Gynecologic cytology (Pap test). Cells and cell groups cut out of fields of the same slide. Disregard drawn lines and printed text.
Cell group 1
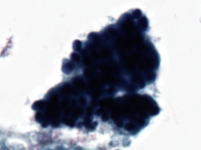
{"finding": "endocervical cell(s)", "category": "normal cellular component"}
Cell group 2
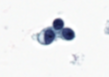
{"finding": "endocervical cell(s)", "category": "normal cellular component"}
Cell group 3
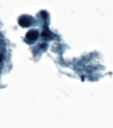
{"finding": "atypical endocervical cells, NOS", "category": "epithelial cell abnormality, glandular"}
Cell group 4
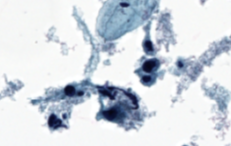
{"finding": "atypical endocervical cells, NOS", "category": "epithelial cell abnormality, glandular"}
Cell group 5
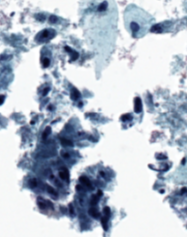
{"finding": "atypical glandular cells, NOS", "category": "epithelial cell abnormality, glandular"}